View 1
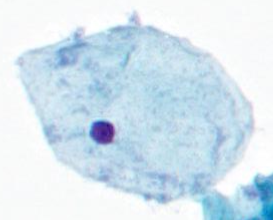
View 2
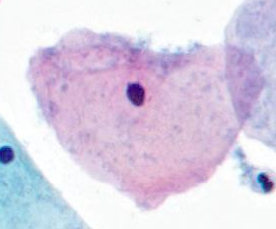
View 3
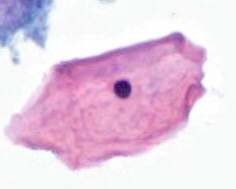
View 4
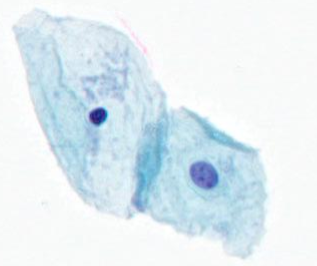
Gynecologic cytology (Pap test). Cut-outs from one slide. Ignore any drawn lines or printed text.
View 1: intermediate squamous cell(s)
View 2: superficial squamous cell(s)
View 3: superficial squamous cell(s)
View 4: intermediate squamous cell(s)